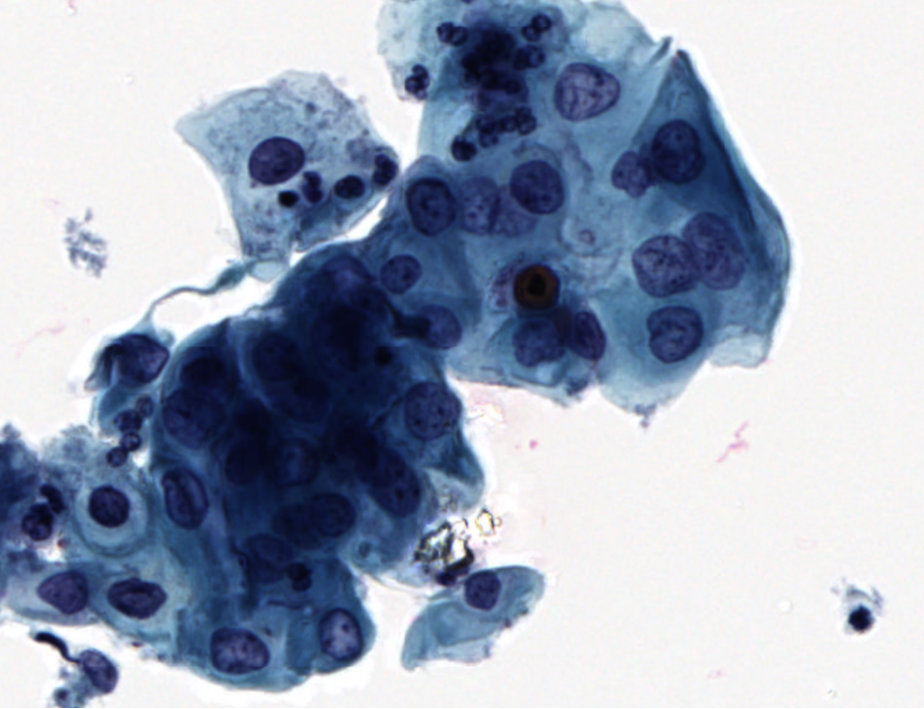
Pap test, light microscopy.
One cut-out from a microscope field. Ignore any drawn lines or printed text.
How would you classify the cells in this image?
This shows low-grade squamous intraepithelial lesion (LSIL).